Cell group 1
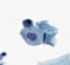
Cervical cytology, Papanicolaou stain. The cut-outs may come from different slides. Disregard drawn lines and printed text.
Parabasal cell(s). Category: normal cellular component.
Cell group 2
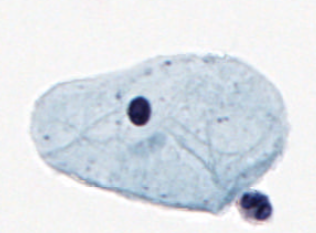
This shows superficial squamous cell(s).
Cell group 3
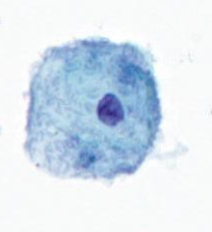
Seen here: Gardnerella vaginalis (category: organism).